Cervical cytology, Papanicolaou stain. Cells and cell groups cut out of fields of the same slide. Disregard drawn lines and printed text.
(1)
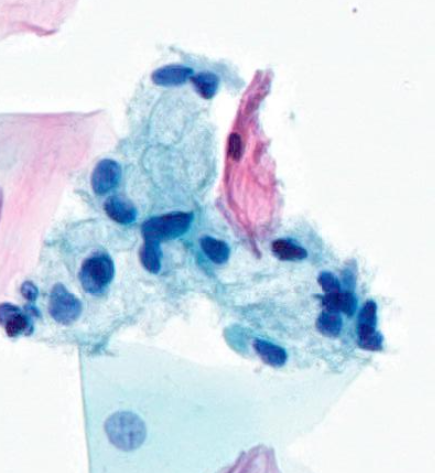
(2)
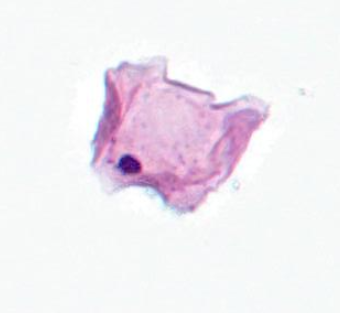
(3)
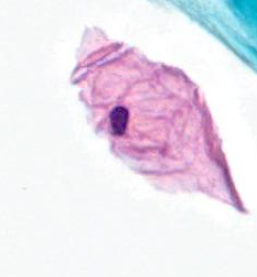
{"image_1": "endocervical cell(s)", "image_2": "superficial squamous cell(s)", "image_3": "superficial squamous cell(s)"}